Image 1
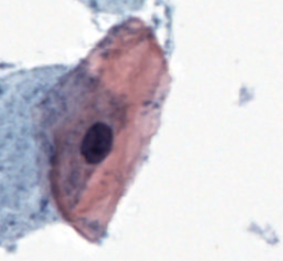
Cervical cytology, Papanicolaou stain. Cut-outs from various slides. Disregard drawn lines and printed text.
Seen here: superficial squamous cell(s) (category: normal cellular component).
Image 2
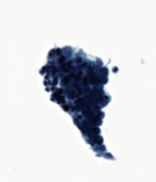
Seen here: atypical glandular cells, favor neoplastic (category: epithelial cell abnormality, glandular).
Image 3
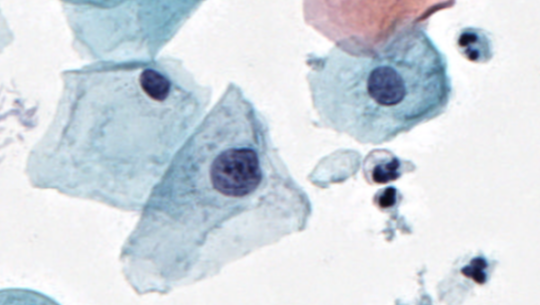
Read as intermediate squamous cell(s).